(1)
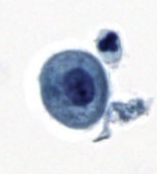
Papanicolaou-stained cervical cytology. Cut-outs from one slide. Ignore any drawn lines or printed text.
{"finding": "squamous metaplasia", "category": "non-neoplastic finding"}
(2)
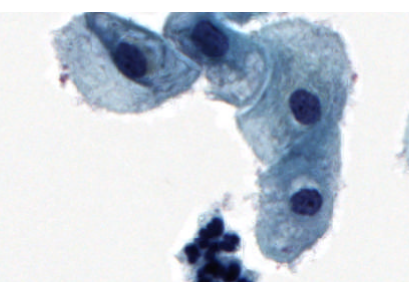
{"finding": "parabasal cell(s)", "category": "normal cellular component"}
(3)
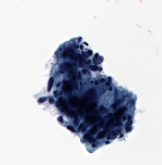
{"finding": "HSIL", "category": "epithelial cell abnormality, squamous"}
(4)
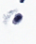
{"finding": "HSIL", "category": "epithelial cell abnormality, squamous"}
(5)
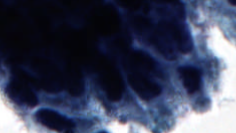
{"finding": "HSIL", "category": "epithelial cell abnormality, squamous"}